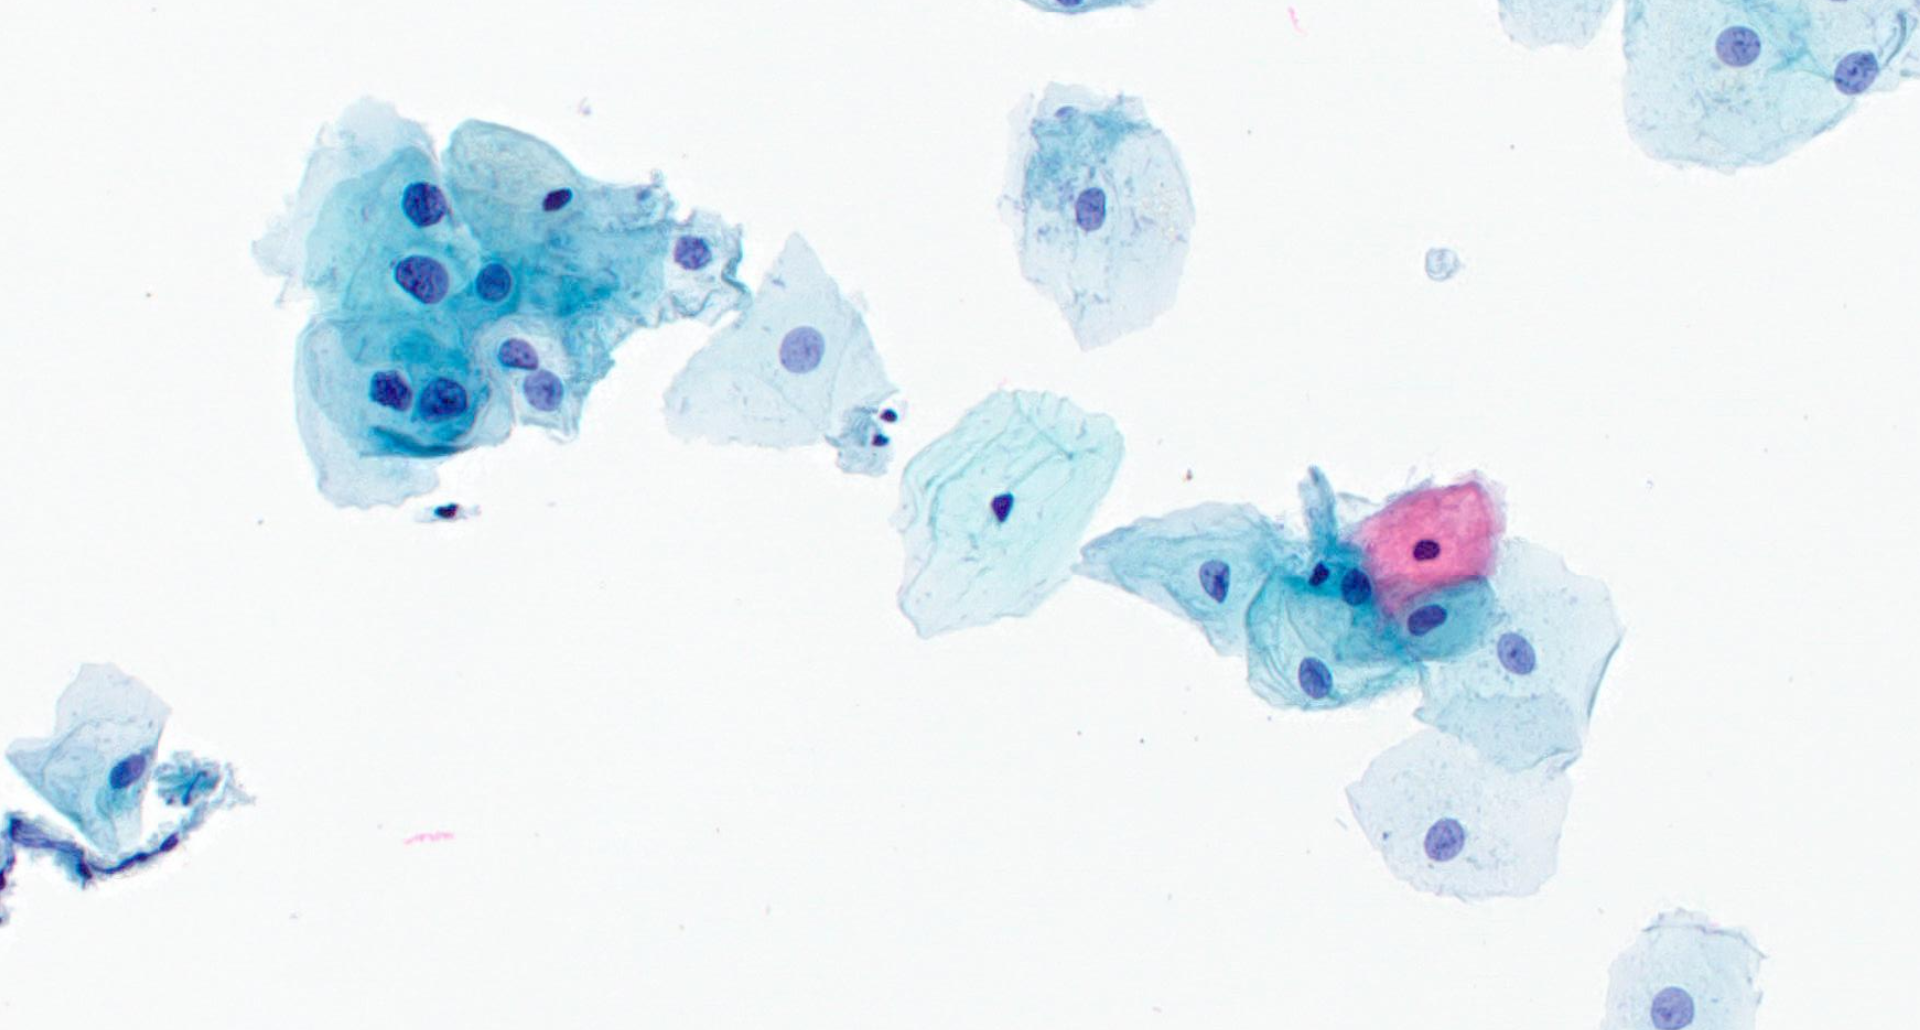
Papanicolaou-stained cervical cytology.
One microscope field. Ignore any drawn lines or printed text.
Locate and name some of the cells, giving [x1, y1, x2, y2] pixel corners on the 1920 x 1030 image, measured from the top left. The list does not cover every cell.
1. Intermediate squamous cell(s): [5, 656, 192, 879]
2. Intermediate squamous cell(s): [638, 221, 898, 457]
3. Superficial squamous cell(s): [880, 383, 1144, 645]
4. Intermediate squamous cell(s): [977, 65, 1238, 365]
5. Intermediate squamous cell(s): [1074, 428, 1642, 900]